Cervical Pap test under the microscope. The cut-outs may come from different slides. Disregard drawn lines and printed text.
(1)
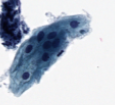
Finding: squamous metaplasia
Category: non-neoplastic finding
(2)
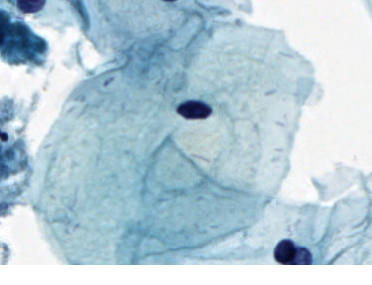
Finding: superficial squamous cell(s)
Category: normal cellular component
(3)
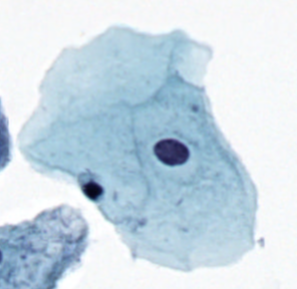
Finding: intermediate squamous cell(s)
Category: normal cellular component